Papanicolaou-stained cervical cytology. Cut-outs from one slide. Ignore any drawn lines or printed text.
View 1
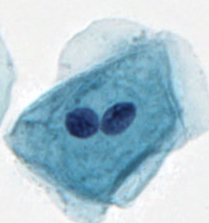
Finding: intermediate squamous cell(s)
Category: normal cellular component
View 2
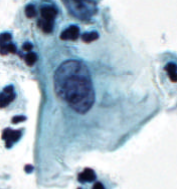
Finding: intermediate squamous cell(s)
Category: normal cellular component
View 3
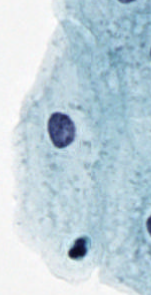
Finding: intermediate squamous cell(s)
Category: normal cellular component
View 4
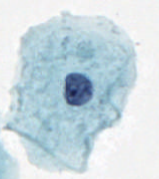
Finding: intermediate squamous cell(s)
Category: normal cellular component
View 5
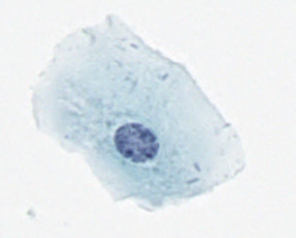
Finding: intermediate squamous cell(s)
Category: normal cellular component
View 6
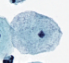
Finding: intermediate squamous cell(s)
Category: normal cellular component
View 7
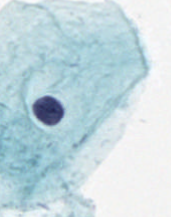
Finding: intermediate squamous cell(s)
Category: normal cellular component
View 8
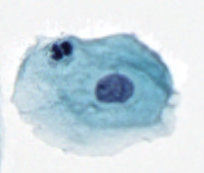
Finding: intermediate squamous cell(s)
Category: normal cellular component